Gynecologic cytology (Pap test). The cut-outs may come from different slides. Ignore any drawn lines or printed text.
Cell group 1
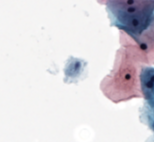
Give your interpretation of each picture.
Trichomonas vaginalis.
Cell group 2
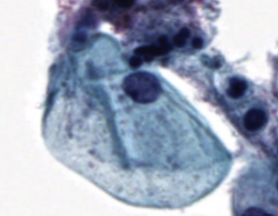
Interpretation: intermediate squamous cell(s).
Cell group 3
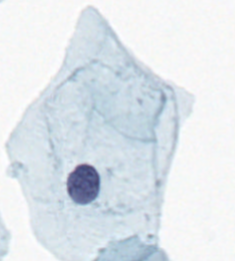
Read as intermediate squamous cell(s).
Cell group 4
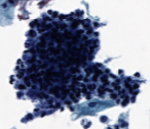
Read as neutrophil(s).
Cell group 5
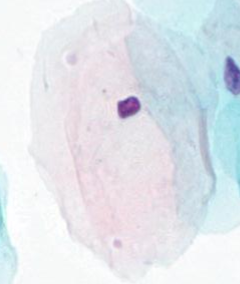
Read as superficial squamous cell(s).
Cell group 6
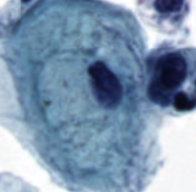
Intermediate squamous cell(s). Category: normal cellular component.